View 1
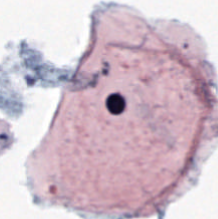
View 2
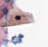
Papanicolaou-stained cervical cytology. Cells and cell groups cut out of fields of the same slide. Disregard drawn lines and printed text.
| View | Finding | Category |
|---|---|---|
| 1 | superficial squamous cell(s) | normal cellular component |
| 2 | keratotic change | non-neoplastic finding |